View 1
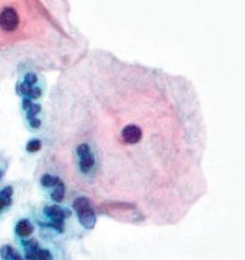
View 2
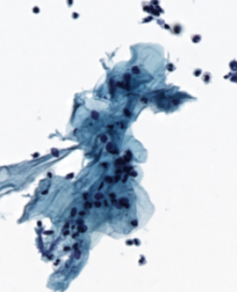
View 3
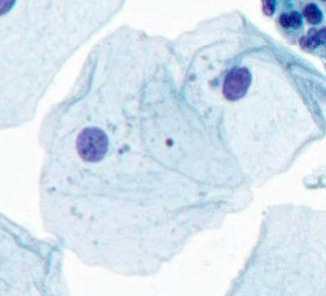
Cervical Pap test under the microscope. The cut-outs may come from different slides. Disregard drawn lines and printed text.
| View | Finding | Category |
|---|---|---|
| 1 | superficial squamous cell(s) | normal cellular component |
| 2 | intermediate squamous cell(s) | normal cellular component |
| 3 | intermediate squamous cell(s) | normal cellular component |